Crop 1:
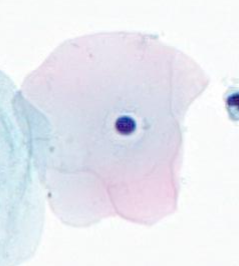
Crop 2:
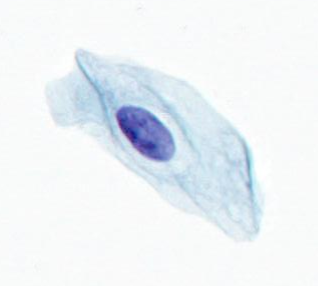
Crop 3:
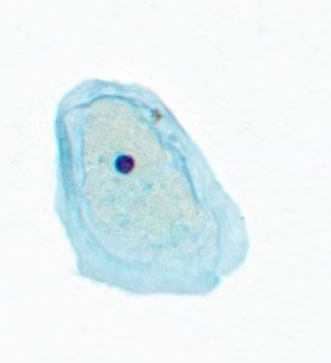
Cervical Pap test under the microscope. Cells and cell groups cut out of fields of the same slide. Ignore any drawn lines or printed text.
Crop 1: superficial squamous cell(s)
Crop 2: atypical squamous cells of undetermined significance (ASC-US)
Crop 3: superficial squamous cell(s)